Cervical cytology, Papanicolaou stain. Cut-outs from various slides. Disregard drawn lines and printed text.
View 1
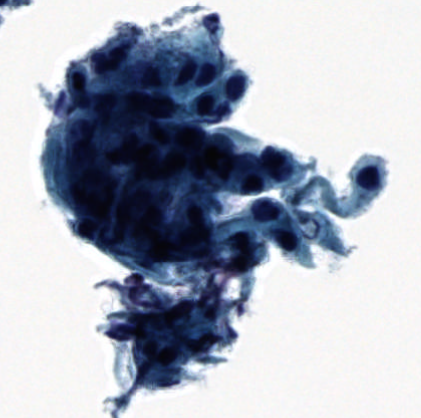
Squamous metaplasia.
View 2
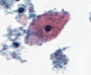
The finding here is superficial squamous cell(s).
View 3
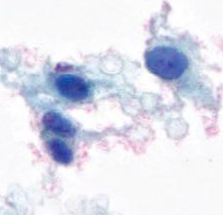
The finding here is HSIL.
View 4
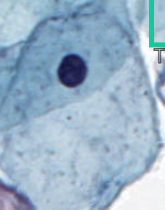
Intermediate squamous cell(s).